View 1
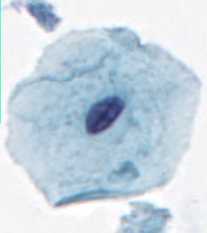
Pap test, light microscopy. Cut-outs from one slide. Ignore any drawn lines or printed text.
This shows intermediate squamous cell(s).
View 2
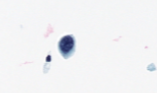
Interpretation: ASC-H.
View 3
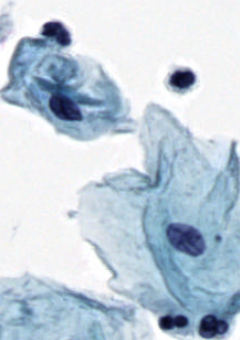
Seen here: intermediate squamous cell(s) (category: normal cellular component).